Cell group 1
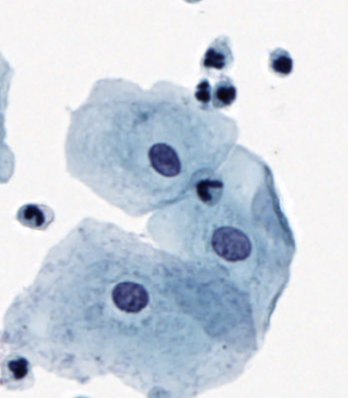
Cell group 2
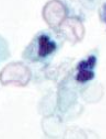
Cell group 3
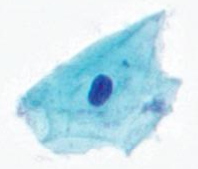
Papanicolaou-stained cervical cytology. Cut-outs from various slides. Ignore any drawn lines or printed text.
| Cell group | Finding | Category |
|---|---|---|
| 1 | intermediate squamous cell(s) | normal cellular component |
| 2 | neutrophil(s) | - |
| 3 | intermediate squamous cell(s) | normal cellular component |